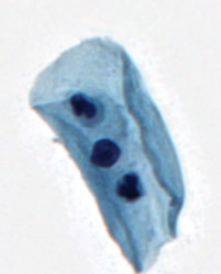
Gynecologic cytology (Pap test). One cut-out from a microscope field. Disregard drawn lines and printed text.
Finding: intermediate squamous cell(s)
Category: normal cellular component